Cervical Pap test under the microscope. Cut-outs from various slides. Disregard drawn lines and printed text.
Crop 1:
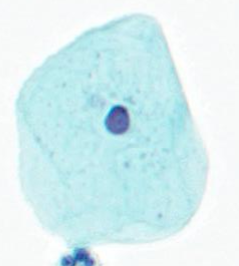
Read as superficial squamous cell(s).
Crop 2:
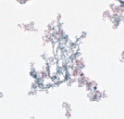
Interpretation: fungal organisms morphologically consistent with Candida spp.
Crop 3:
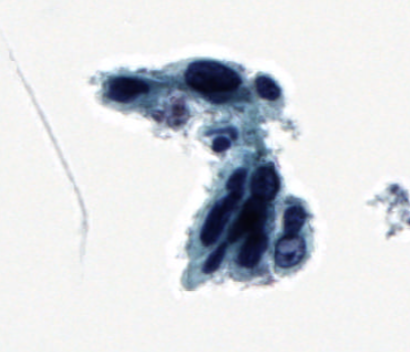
Squamous cell carcinoma (SCC). Category: epithelial cell abnormality, squamous.
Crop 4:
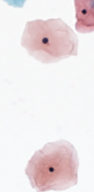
Interpretation: superficial squamous cell(s).
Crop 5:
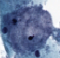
The finding here is Gardnerella vaginalis.